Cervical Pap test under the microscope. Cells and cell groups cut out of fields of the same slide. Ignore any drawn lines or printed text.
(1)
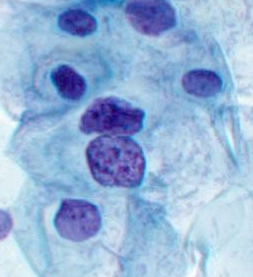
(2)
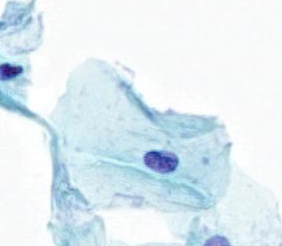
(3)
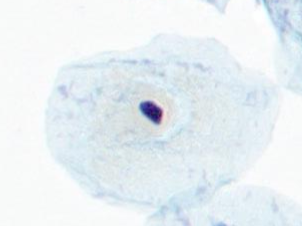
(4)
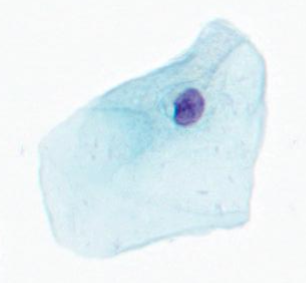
Image 1: low-grade squamous intraepithelial lesion (LSIL)
Image 2: atypical squamous cells of undetermined significance (ASC-US)
Image 3: superficial squamous cell(s)
Image 4: atypical squamous cells of undetermined significance (ASC-US)